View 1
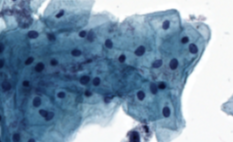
Cervical Pap test under the microscope.
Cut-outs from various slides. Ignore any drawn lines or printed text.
{"finding": "intermediate squamous cell(s)", "category": "normal cellular component"}
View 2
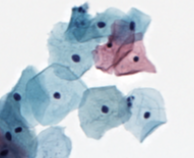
{"finding": "superficial squamous cell(s)", "category": "normal cellular component"}
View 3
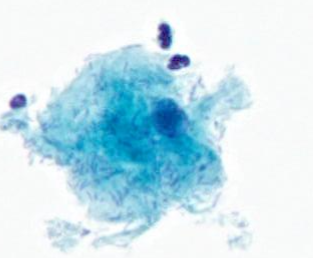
{"finding": "Gardnerella vaginalis", "category": "organism"}
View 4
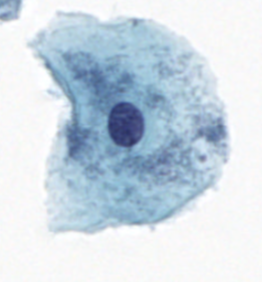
{"finding": "intermediate squamous cell(s)", "category": "normal cellular component"}
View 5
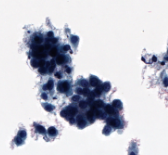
{"finding": "squamous cell carcinoma", "category": "epithelial cell abnormality, squamous"}
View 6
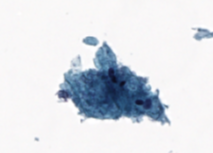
{"finding": "Gardnerella vaginalis", "category": "organism"}
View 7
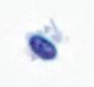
{"finding": "lymphocyte(s)"}
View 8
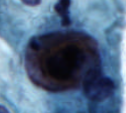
{"finding": "ASC-H", "category": "epithelial cell abnormality, squamous"}